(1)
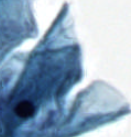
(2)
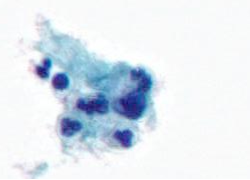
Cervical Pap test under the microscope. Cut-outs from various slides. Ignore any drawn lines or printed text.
{"image_1": "superficial squamous cell(s)", "image_2": "neutrophil(s)"}